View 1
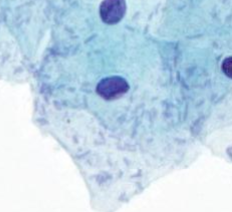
Pap test, light microscopy.
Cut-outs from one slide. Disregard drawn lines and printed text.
{"finding": "intermediate squamous cell(s)", "category": "normal cellular component"}
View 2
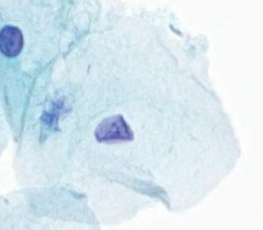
{"finding": "intermediate squamous cell(s)", "category": "normal cellular component"}
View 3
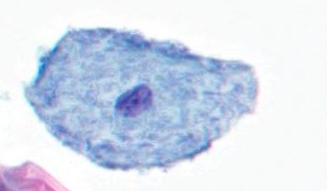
{"finding": "Gardnerella vaginalis", "category": "organism"}
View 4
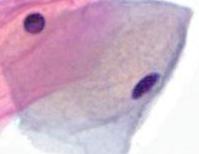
{"finding": "superficial squamous cell(s)", "category": "normal cellular component"}
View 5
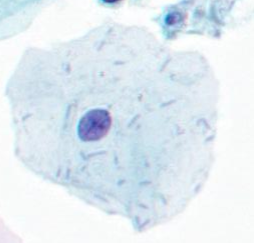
{"finding": "intermediate squamous cell(s)", "category": "normal cellular component"}
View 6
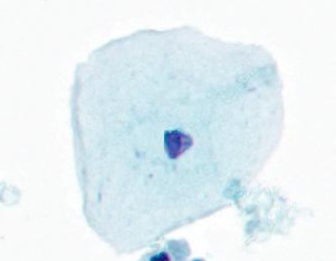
{"finding": "superficial squamous cell(s)", "category": "normal cellular component"}